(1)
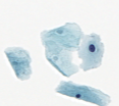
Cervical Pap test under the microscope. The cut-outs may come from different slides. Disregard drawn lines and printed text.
This shows superficial squamous cell(s).
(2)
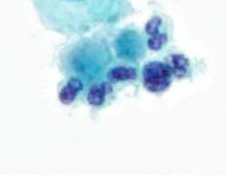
Interpretation: polymorphonuclear neutrophil(s).